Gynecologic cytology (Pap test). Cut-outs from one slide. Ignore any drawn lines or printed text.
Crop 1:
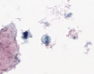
Finding: Trichomonas vaginalis
Category: organism
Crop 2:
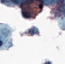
Finding: Trichomonas vaginalis
Category: organism
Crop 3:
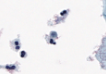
Finding: Trichomonas vaginalis
Category: organism
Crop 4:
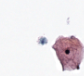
Finding: Trichomonas vaginalis
Category: organism
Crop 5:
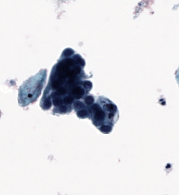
Finding: endocervical cell(s)
Category: normal cellular component
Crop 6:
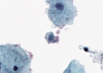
Finding: Trichomonas vaginalis
Category: organism